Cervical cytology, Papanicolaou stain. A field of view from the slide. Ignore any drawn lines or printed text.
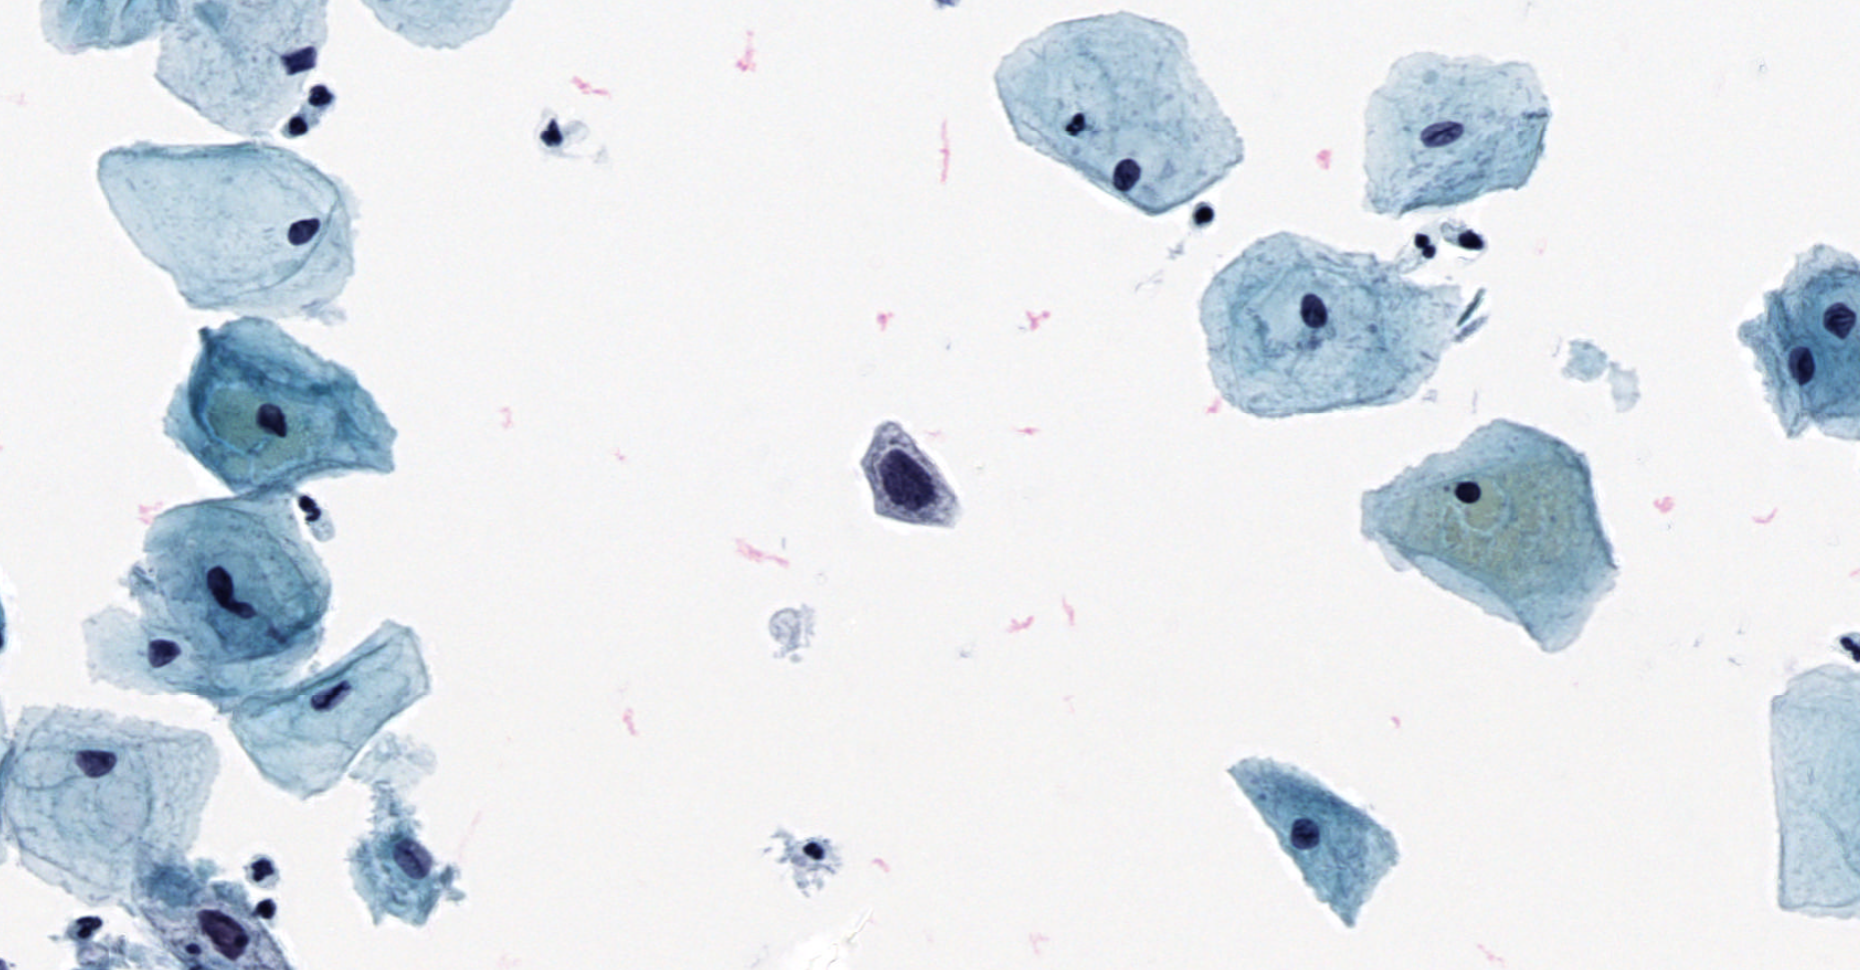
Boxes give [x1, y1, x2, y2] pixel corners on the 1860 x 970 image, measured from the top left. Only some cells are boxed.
- [0, 578, 483, 970]: intermediate squamous cell(s)
- [68, 117, 371, 318]: superficial squamous cell(s)
- [87, 309, 470, 543]: intermediate squamous cell(s)
- [940, 0, 1348, 259]: intermediate squamous cell(s)
- [1154, 733, 1490, 943]: intermediate squamous cell(s)
- [1346, 0, 1611, 261]: intermediate squamous cell(s)
- [1377, 377, 1663, 661]: superficial squamous cell(s)